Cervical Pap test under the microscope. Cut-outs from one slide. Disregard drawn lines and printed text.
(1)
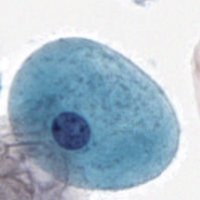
Seen here: intermediate squamous cell(s) (category: normal cellular component).
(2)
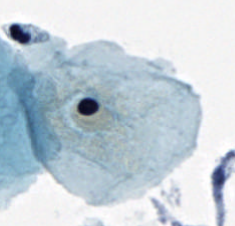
The finding here is intermediate squamous cell(s).